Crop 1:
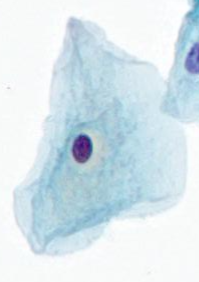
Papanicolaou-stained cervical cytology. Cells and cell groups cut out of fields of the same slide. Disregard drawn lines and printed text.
Finding: superficial squamous cell(s)
Category: normal cellular component
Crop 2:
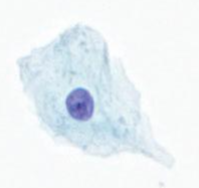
Finding: intermediate squamous cell(s)
Category: normal cellular component
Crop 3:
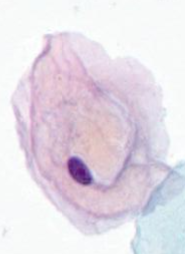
Finding: superficial squamous cell(s)
Category: normal cellular component
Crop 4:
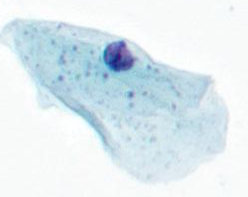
Finding: intermediate squamous cell(s)
Category: normal cellular component
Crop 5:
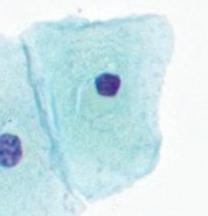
Finding: intermediate squamous cell(s)
Category: normal cellular component